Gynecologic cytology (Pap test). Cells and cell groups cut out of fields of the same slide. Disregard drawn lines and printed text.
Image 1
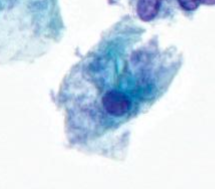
The finding here is Gardnerella vaginalis (shift in flora suggestive of bacterial vaginosis).
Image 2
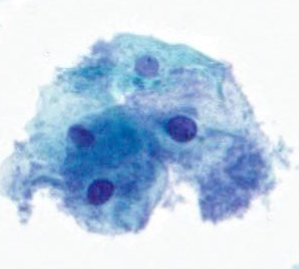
The finding here is Gardnerella vaginalis (shift in flora suggestive of bacterial vaginosis).
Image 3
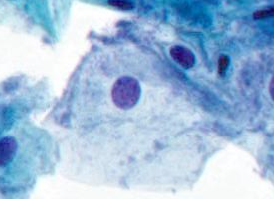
Interpretation: Gardnerella vaginalis (shift in flora suggestive of bacterial vaginosis).
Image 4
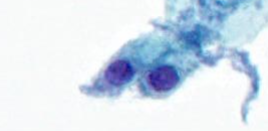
This shows endocervical glandular cell(s).
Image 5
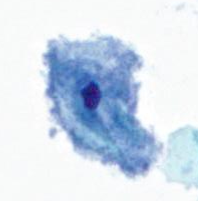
Interpretation: Gardnerella vaginalis (shift in flora suggestive of bacterial vaginosis).
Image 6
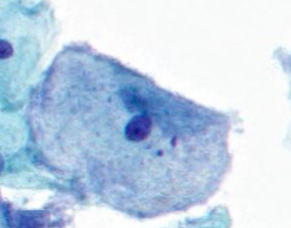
Interpretation: Gardnerella vaginalis (shift in flora suggestive of bacterial vaginosis).